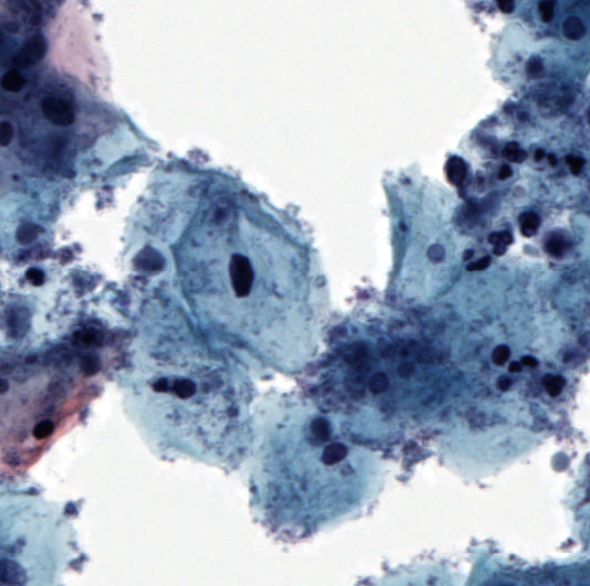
Cervical Pap test under the microscope.
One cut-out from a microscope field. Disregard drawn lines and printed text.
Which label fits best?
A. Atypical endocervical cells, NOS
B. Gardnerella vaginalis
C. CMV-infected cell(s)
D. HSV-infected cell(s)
B. Gardnerella vaginalis